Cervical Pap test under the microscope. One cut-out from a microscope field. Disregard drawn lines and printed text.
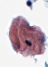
{"finding": "superficial squamous cell(s)", "category": "normal cellular component"}